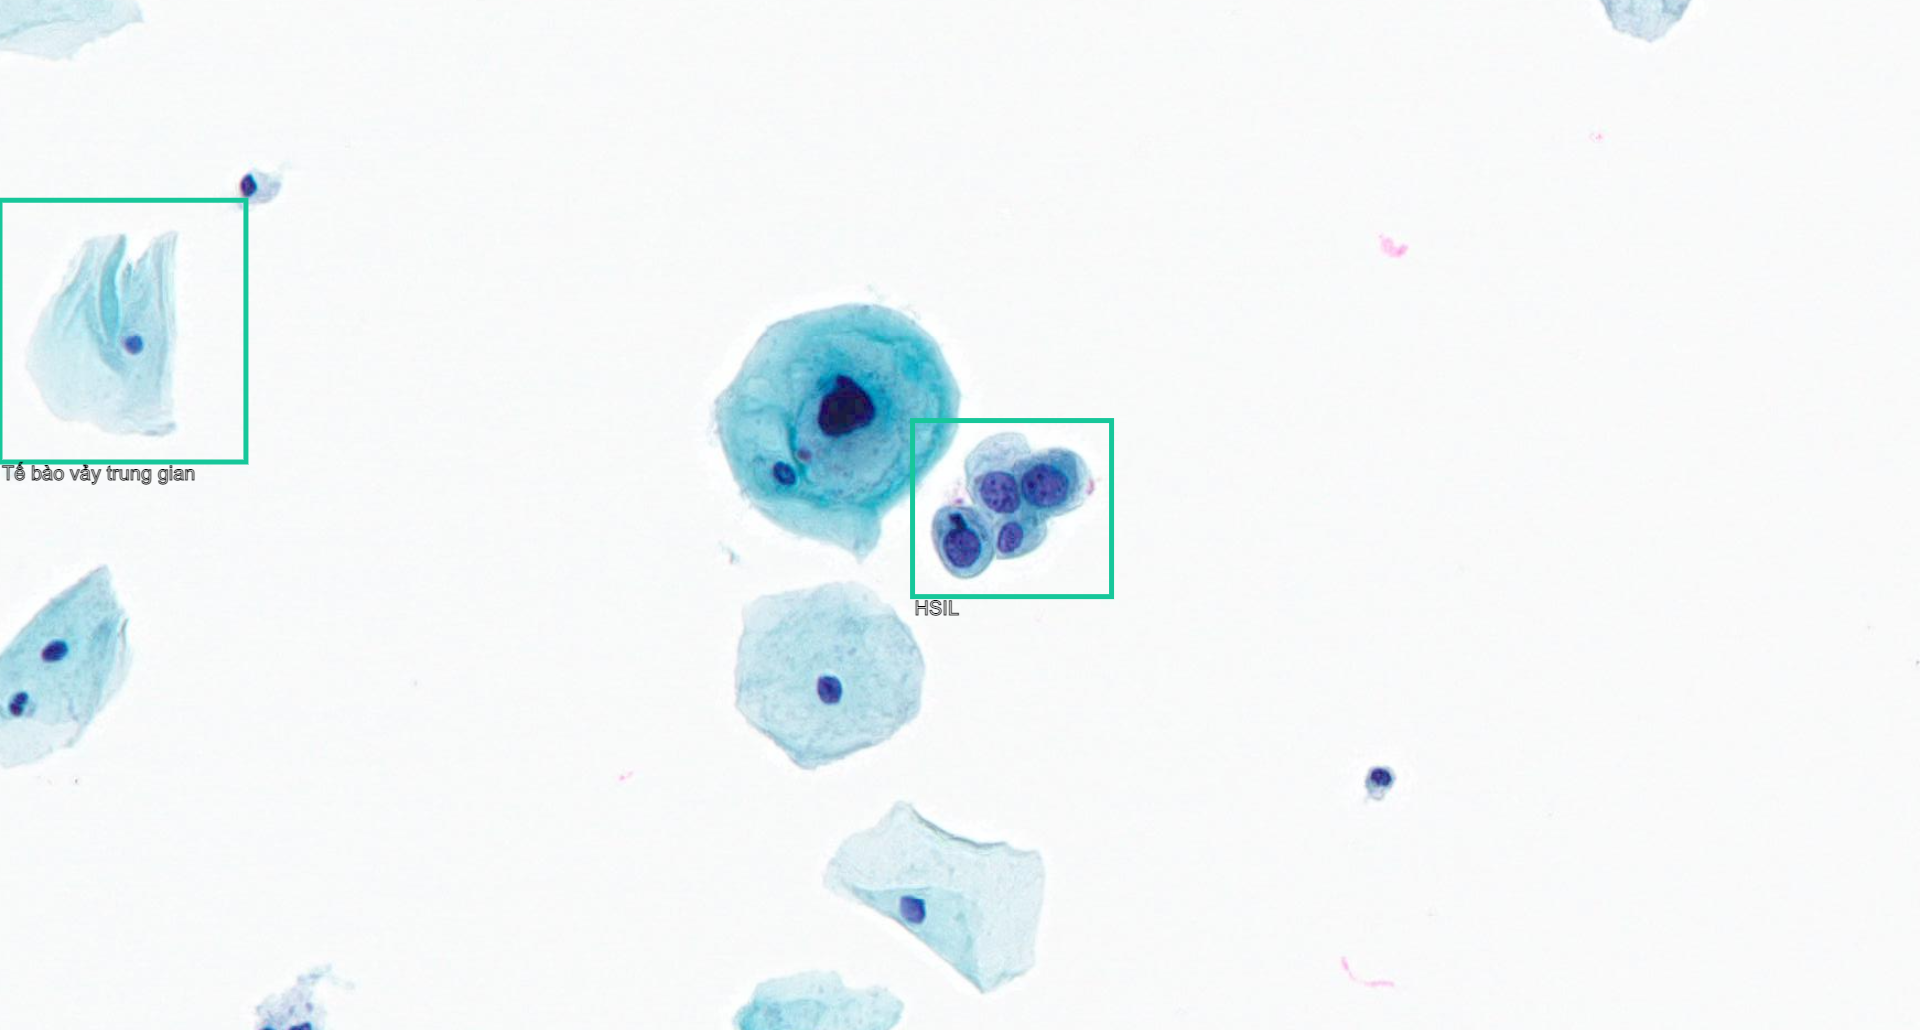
Cervical Pap test under the microscope.
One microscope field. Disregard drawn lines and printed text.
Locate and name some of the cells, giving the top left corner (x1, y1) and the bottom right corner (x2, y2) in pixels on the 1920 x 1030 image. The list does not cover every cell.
Intermediate squamous cell(s) at x1=0, y1=200, x2=246, y2=462
Intermediate squamous cell(s) at x1=801, y1=773, x2=1085, y2=1006
High-grade squamous intraepithelial lesion (HSIL) at x1=913, y1=421, x2=1112, y2=597